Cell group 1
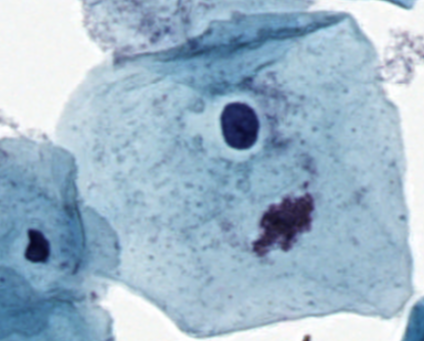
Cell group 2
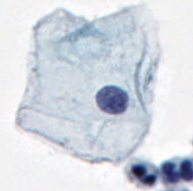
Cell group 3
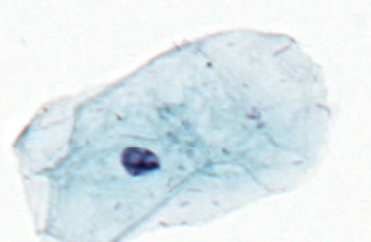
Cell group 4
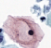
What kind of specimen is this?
Cervical Pap test under the microscope.
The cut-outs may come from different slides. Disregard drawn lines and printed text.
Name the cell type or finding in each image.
Cell group 1: intermediate squamous cell(s)
Cell group 2: intermediate squamous cell(s)
Cell group 3: intermediate squamous cell(s)
Cell group 4: superficial squamous cell(s)